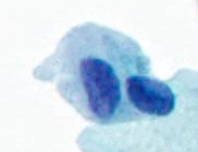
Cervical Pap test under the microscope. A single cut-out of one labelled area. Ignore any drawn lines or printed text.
LSIL.